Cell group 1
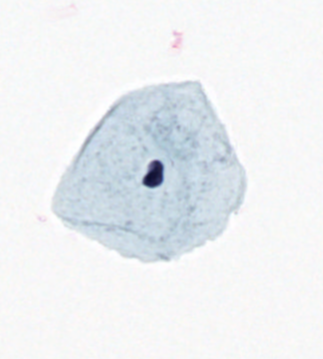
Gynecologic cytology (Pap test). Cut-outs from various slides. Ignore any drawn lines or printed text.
{"finding": "superficial squamous cell(s)", "category": "normal cellular component"}
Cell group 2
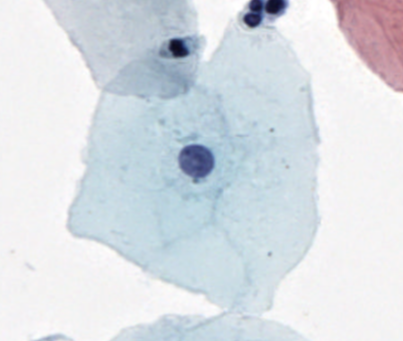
{"finding": "intermediate squamous cell(s)", "category": "normal cellular component"}
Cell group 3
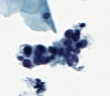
{"finding": "endocervical cell(s)", "category": "normal cellular component"}
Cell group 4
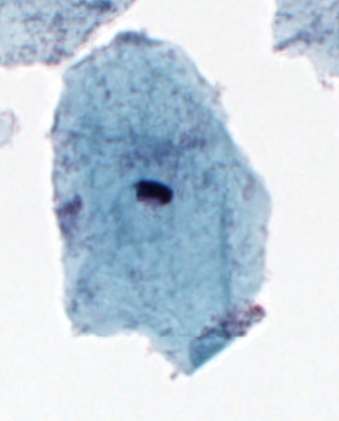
{"finding": "superficial squamous cell(s)", "category": "normal cellular component"}
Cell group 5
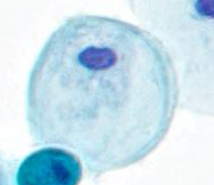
{"finding": "intermediate squamous cell(s)", "category": "normal cellular component"}